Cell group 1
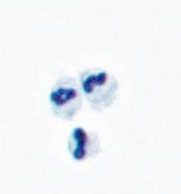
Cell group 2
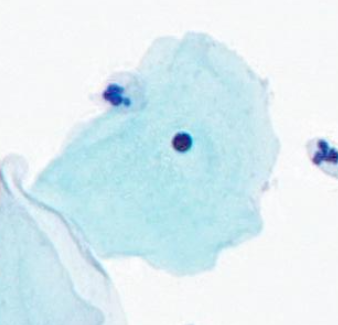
Cervical cytology, Papanicolaou stain.
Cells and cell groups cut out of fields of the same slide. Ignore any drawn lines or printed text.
Cell group 1: neutrophil(s)
Cell group 2: superficial squamous cell(s)